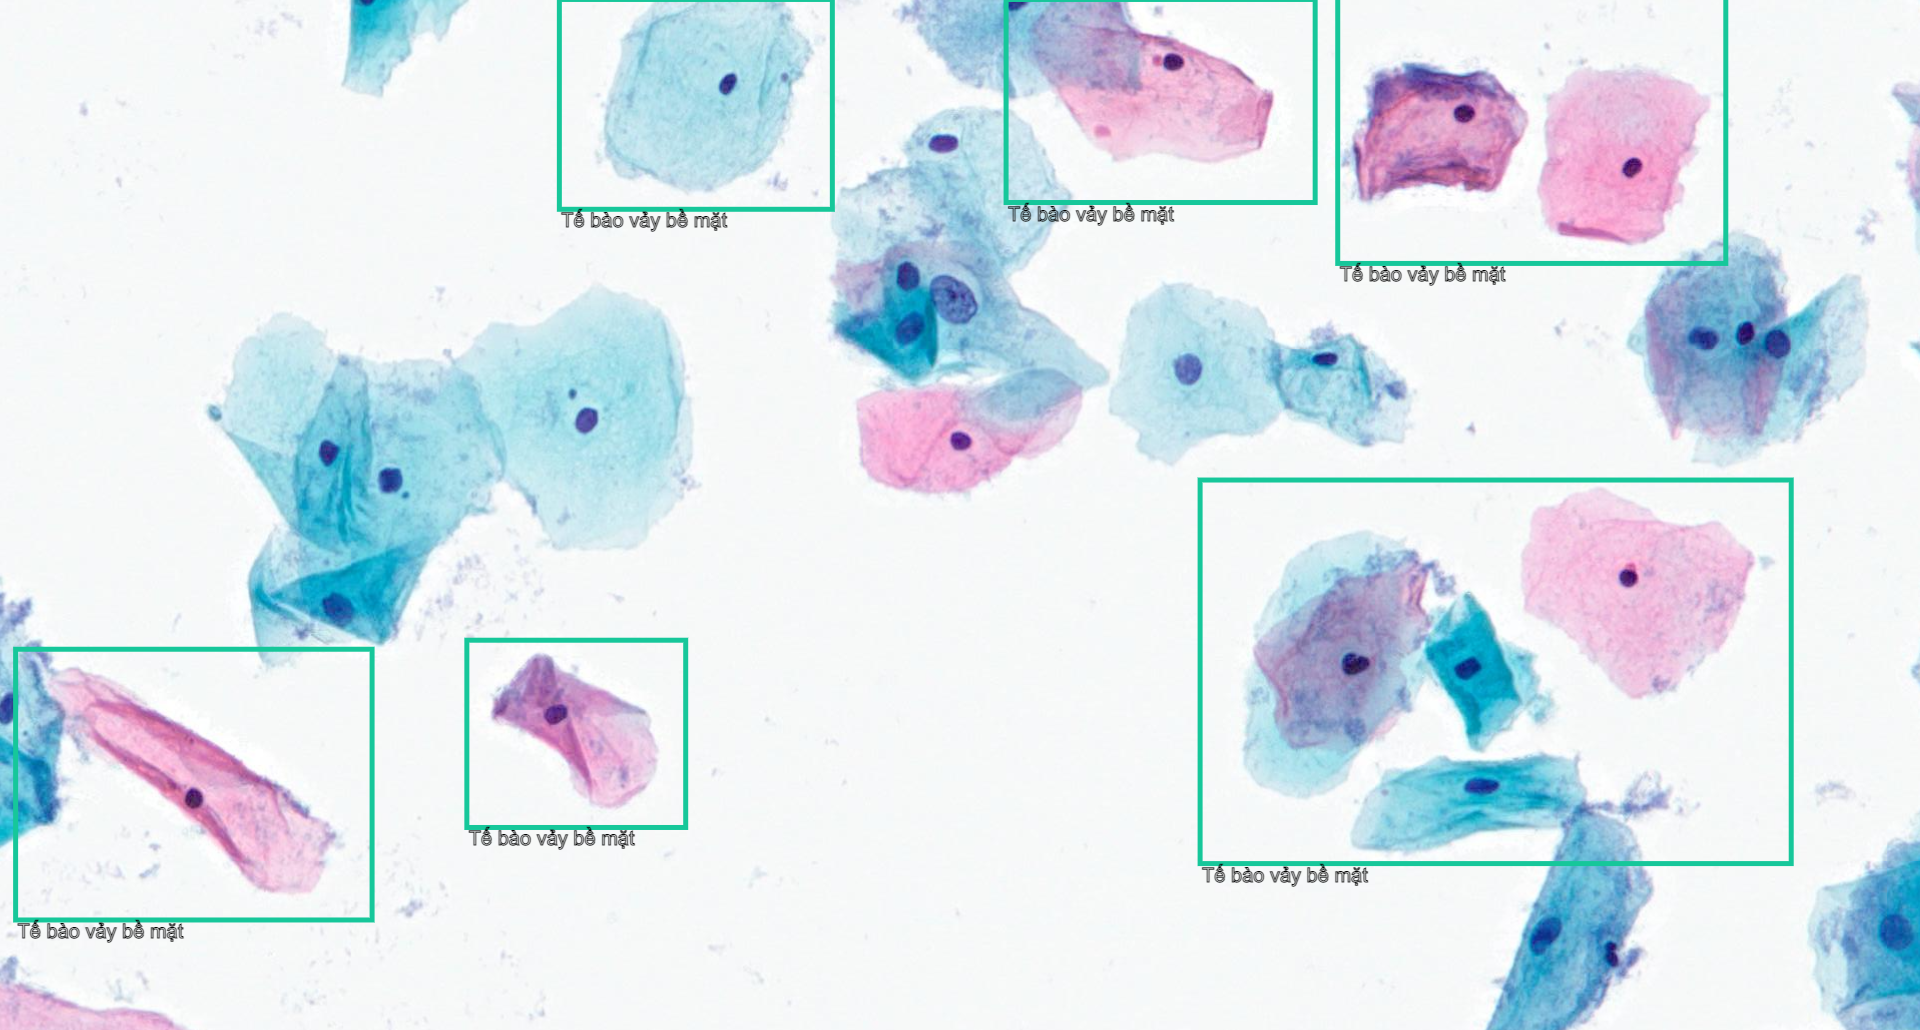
Papanicolaou-stained cervical cytology.
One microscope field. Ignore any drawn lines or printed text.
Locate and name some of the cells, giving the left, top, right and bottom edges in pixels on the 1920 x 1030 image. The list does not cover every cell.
1. Superficial squamous cell(s): left=16, top=649, right=372, bottom=920
2. Intermediate squamous cell(s): left=196, top=478, right=456, bottom=665
3. Superficial squamous cell(s): left=417, top=272, right=767, bottom=579
4. Superficial squamous cell(s): left=467, top=640, right=686, bottom=827
5. Superficial squamous cell(s): left=559, top=0, right=832, bottom=209
6. Atypical squamous cells of undetermined significance (ASC-US): left=799, top=155, right=1117, bottom=415
7. Superficial squamous cell(s): left=1006, top=0, right=1315, bottom=203
8. Atypical squamous cells of undetermined significance (ASC-US): left=1114, top=263, right=1313, bottom=469
9. Superficial squamous cell(s): left=1200, top=480, right=1791, bottom=864
10. Superficial squamous cell(s): left=1338, top=0, right=1726, bottom=263